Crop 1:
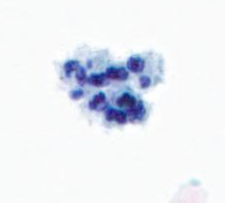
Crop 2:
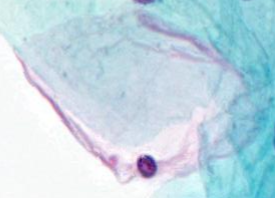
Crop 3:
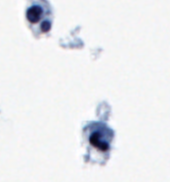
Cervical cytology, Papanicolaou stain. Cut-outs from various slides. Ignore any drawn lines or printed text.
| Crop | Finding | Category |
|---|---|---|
| 1 | polymorphonuclear neutrophil(s) | - |
| 2 | superficial squamous cell(s) | normal cellular component |
| 3 | polymorphonuclear neutrophil(s) | - |